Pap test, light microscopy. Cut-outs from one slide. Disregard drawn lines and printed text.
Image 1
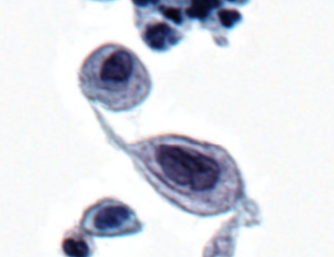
{"finding": "HSIL", "category": "epithelial cell abnormality, squamous"}
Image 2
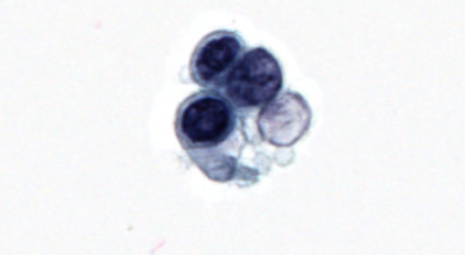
{"finding": "HSIL", "category": "epithelial cell abnormality, squamous"}
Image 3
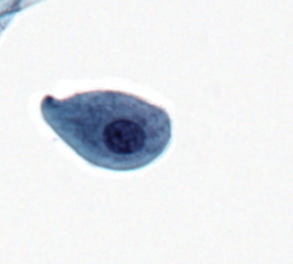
{"finding": "squamous metaplasia", "category": "non-neoplastic finding"}
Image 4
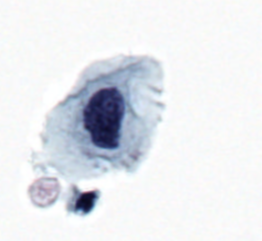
{"finding": "LSIL", "category": "epithelial cell abnormality, squamous"}
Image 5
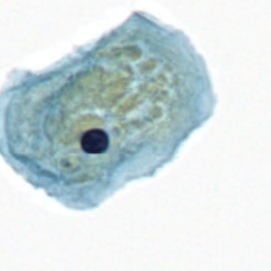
{"finding": "superficial squamous cell(s)", "category": "normal cellular component"}
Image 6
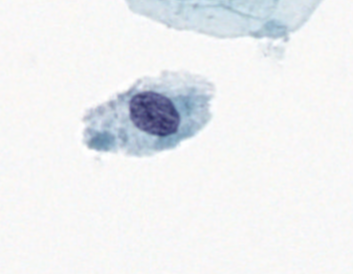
{"finding": "ASC-H", "category": "epithelial cell abnormality, squamous"}
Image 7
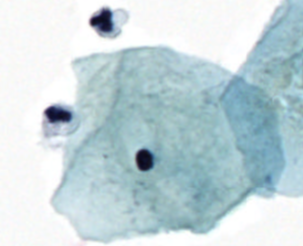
{"finding": "superficial squamous cell(s)", "category": "normal cellular component"}
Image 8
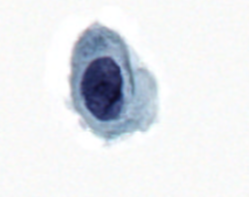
{"finding": "ASC-H", "category": "epithelial cell abnormality, squamous"}